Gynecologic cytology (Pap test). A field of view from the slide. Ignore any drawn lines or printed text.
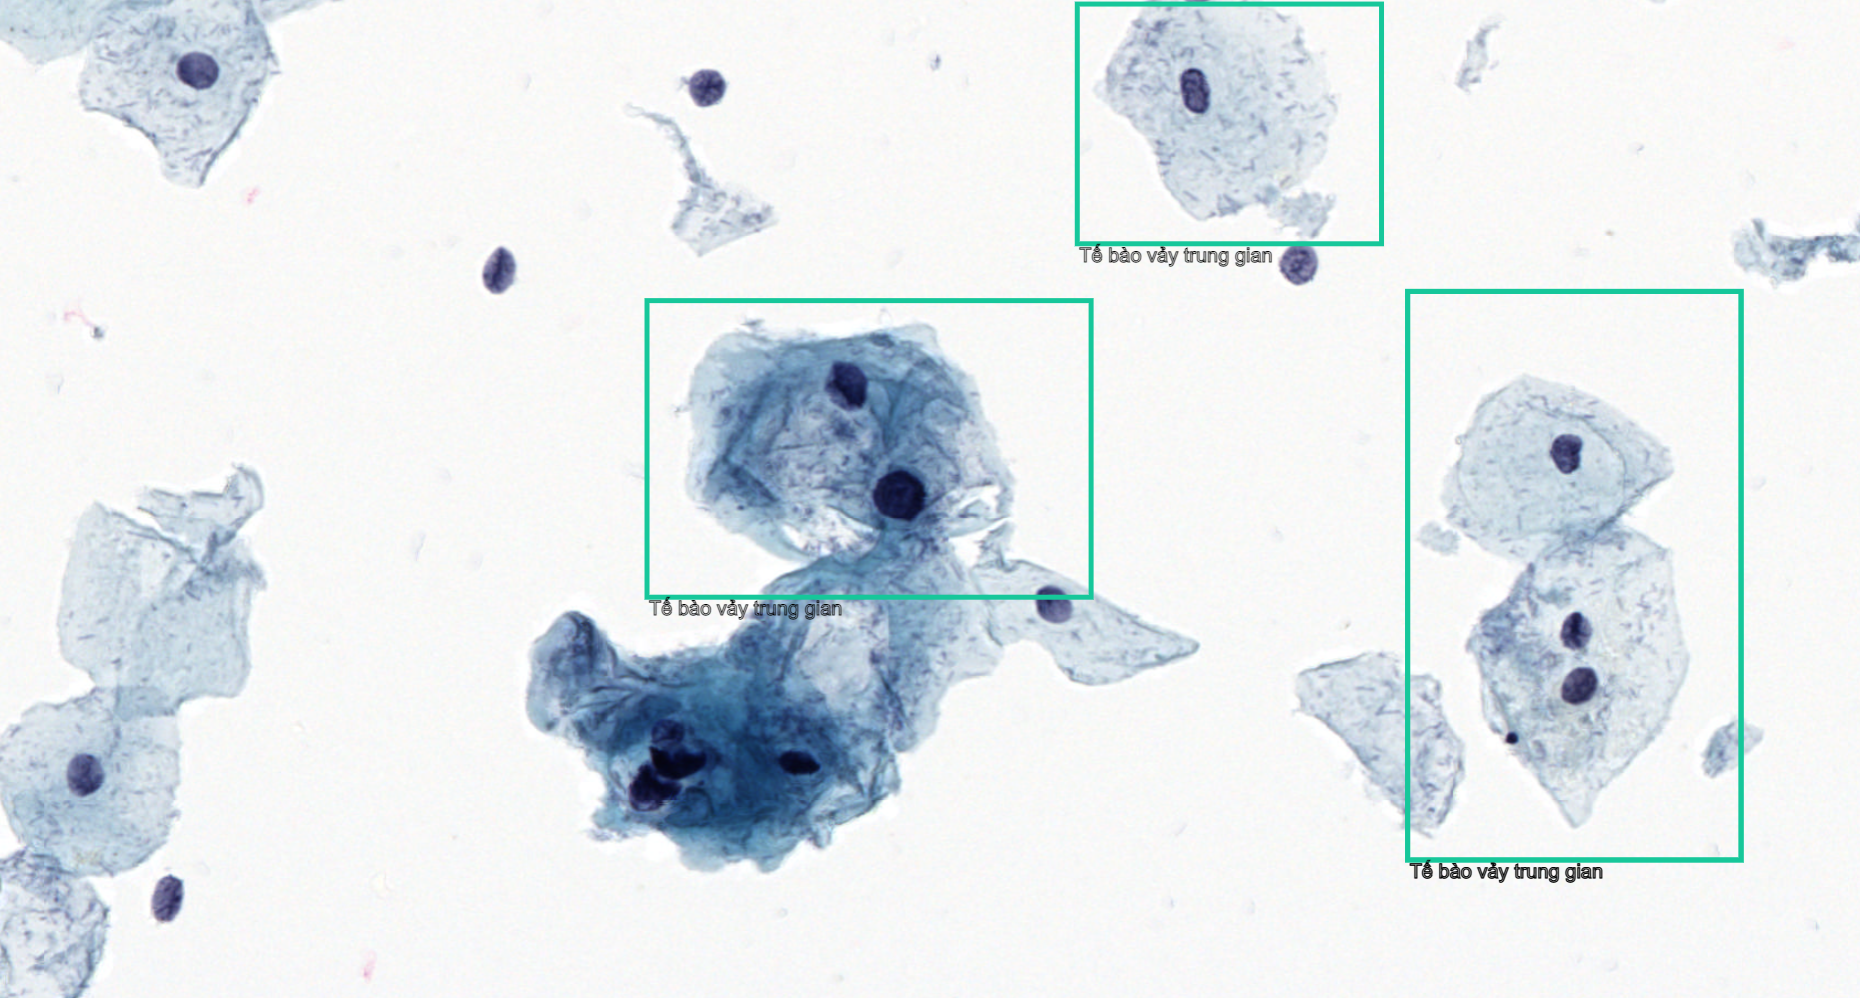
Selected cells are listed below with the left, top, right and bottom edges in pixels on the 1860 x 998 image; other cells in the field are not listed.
Intermediate squamous cell(s) at left=11, top=7, right=363, bottom=230
ASC-US at left=647, top=301, right=1091, bottom=597
Intermediate squamous cell(s) at left=1077, top=4, right=1382, bottom=244
Intermediate squamous cell(s) at left=1408, top=291, right=1741, bottom=860